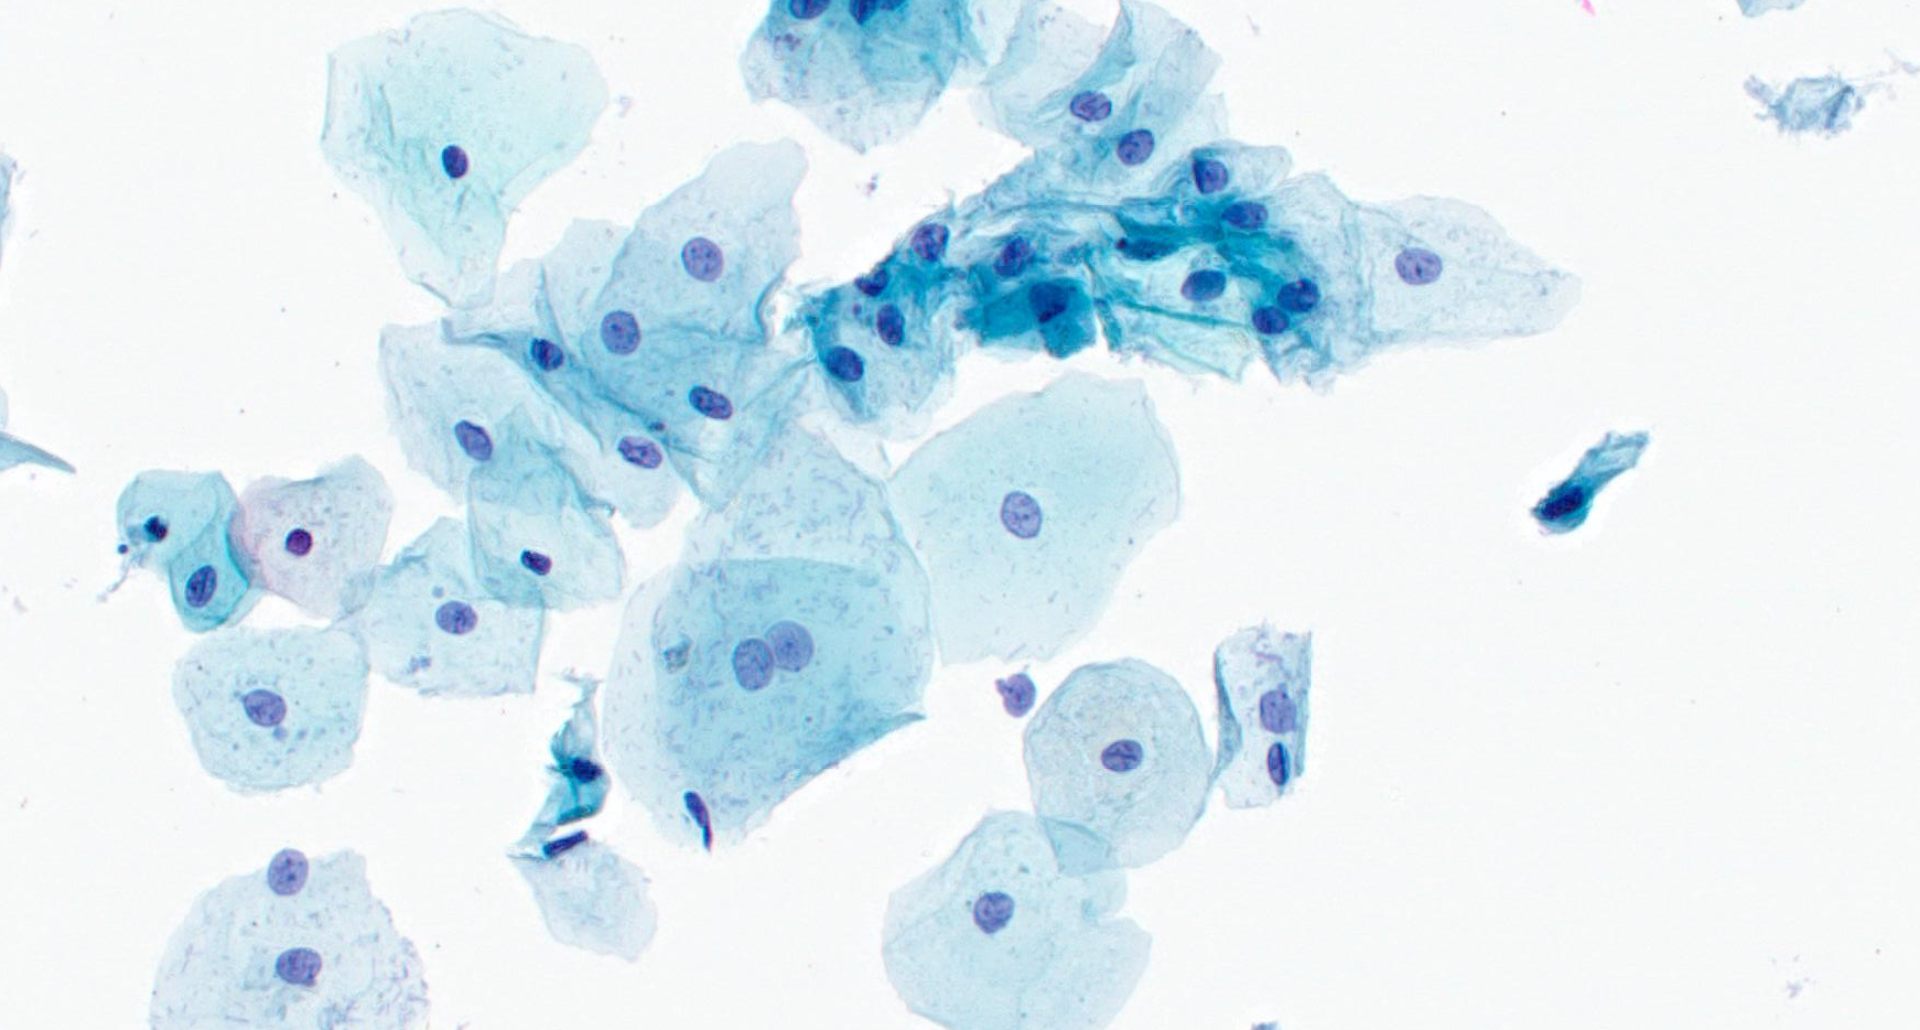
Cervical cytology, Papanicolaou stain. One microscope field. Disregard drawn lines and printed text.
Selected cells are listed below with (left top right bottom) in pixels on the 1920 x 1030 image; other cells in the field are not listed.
1. Intermediate squamous cell(s): (99 435 422 796)
2. Intermediate squamous cell(s): (864 606 1335 1030)